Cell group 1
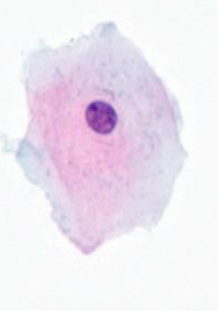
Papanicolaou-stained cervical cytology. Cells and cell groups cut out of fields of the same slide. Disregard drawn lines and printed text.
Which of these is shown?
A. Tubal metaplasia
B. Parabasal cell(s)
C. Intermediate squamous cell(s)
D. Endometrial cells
C. Intermediate squamous cell(s)
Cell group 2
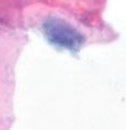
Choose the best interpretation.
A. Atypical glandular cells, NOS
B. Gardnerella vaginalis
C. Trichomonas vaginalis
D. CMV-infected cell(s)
C. Trichomonas vaginalis
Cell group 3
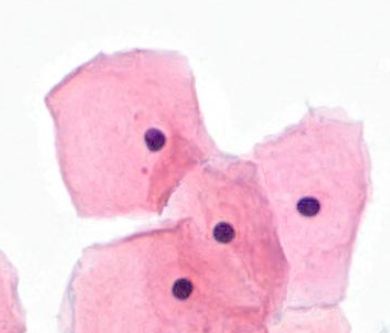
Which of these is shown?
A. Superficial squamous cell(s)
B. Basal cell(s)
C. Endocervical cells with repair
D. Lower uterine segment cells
A. Superficial squamous cell(s)